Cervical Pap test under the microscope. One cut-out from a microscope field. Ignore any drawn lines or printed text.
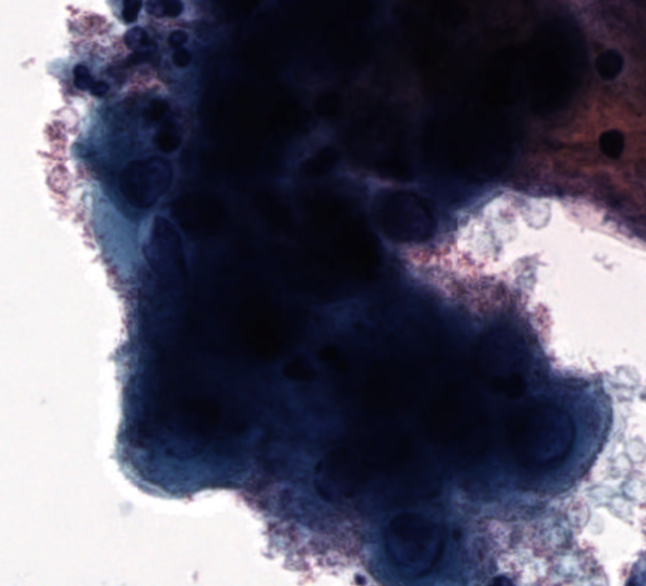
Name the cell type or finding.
HSV-infected cell(s).